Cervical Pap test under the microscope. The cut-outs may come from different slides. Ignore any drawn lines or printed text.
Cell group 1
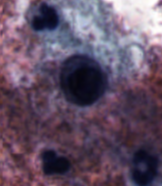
Finding: squamous cell carcinoma
Category: epithelial cell abnormality, squamous
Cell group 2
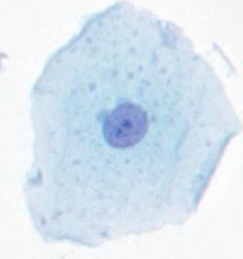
Finding: intermediate squamous cell(s)
Category: normal cellular component
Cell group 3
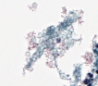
Finding: Candida spp.
Category: organism
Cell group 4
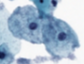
Finding: Gardnerella vaginalis
Category: organism
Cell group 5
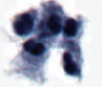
Finding: polymorphonuclear neutrophil(s)
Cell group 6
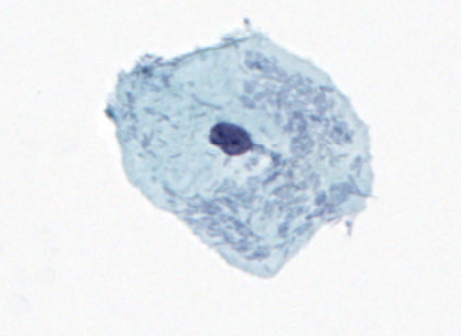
Finding: intermediate squamous cell(s)
Category: normal cellular component
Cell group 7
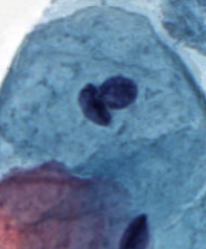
Finding: intermediate squamous cell(s)
Category: normal cellular component
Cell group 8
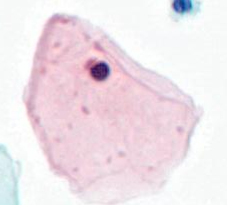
Finding: superficial squamous cell(s)
Category: normal cellular component